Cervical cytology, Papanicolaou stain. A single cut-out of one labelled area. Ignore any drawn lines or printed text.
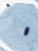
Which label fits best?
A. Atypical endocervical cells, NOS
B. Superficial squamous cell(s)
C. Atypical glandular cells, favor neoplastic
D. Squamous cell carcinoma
B. Superficial squamous cell(s)